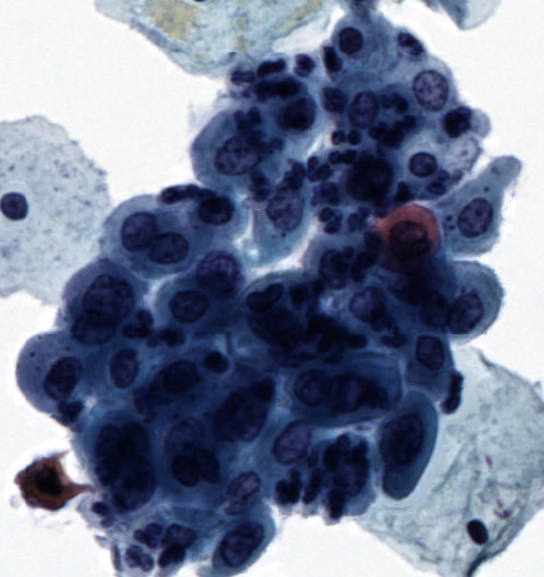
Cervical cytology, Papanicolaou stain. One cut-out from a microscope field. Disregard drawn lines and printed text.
Seen here: HSIL (category: epithelial cell abnormality, squamous).